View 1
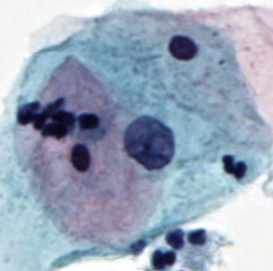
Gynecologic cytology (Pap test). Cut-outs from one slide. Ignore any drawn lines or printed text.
Finding: squamous cell(s) with repair
Category: non-neoplastic finding
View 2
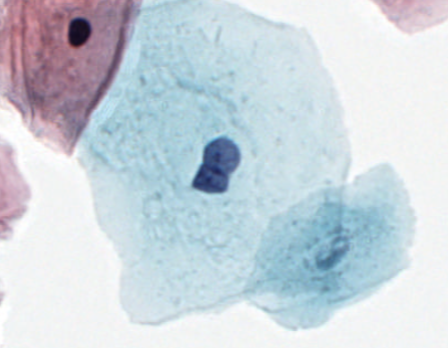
Finding: intermediate squamous cell(s)
Category: normal cellular component
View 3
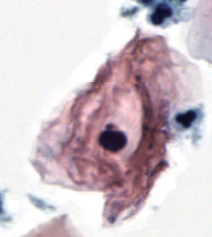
Finding: superficial squamous cell(s)
Category: normal cellular component
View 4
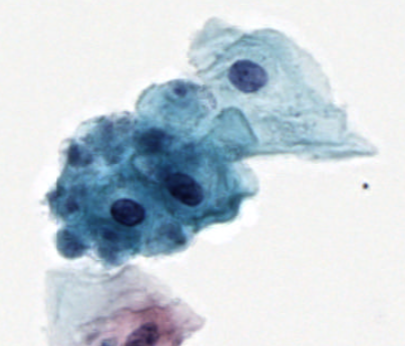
Finding: intermediate squamous cell(s)
Category: normal cellular component